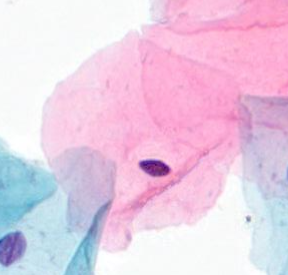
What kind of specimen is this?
Cervical cytology, Papanicolaou stain.
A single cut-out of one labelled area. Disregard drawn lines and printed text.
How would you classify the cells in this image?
Superficial squamous cell(s).